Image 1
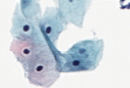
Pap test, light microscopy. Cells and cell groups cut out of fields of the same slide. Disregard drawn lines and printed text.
Finding: superficial squamous cell(s)
Category: normal cellular component
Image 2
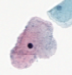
Finding: superficial squamous cell(s)
Category: normal cellular component
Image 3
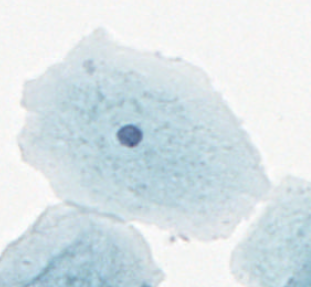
Finding: superficial squamous cell(s)
Category: normal cellular component
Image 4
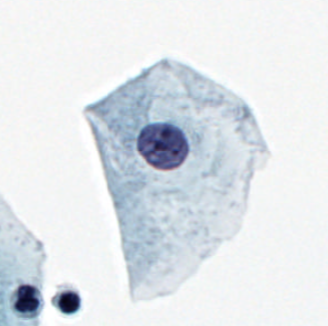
Finding: intermediate squamous cell(s)
Category: normal cellular component